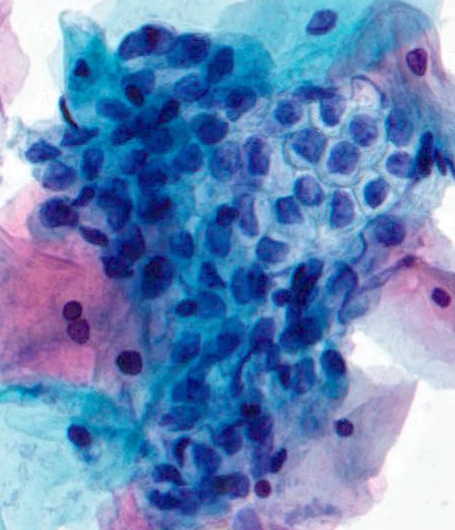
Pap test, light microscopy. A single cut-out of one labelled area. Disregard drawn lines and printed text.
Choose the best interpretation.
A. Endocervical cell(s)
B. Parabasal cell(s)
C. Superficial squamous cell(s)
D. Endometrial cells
A. Endocervical cell(s)